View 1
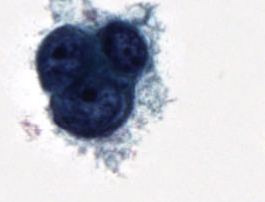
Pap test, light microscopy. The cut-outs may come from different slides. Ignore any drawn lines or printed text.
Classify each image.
Read as adenocarcinoma, not otherwise specified.
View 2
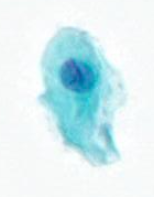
The finding here is squamous metaplasia.
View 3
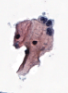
Interpretation: superficial squamous cell(s).
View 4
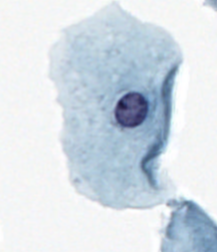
Read as intermediate squamous cell(s).
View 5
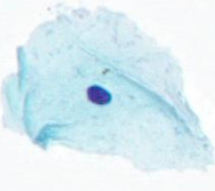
Seen here: superficial squamous cell(s) (category: normal cellular component).